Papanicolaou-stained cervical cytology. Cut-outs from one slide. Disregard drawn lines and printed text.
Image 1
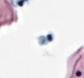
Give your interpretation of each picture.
Trichomonas vaginalis. Category: organism.
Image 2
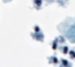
Trichomonas vaginalis. Category: organism.
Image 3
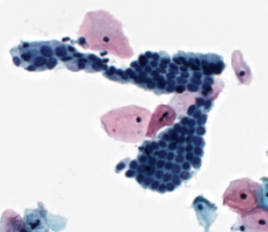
Endocervical cell(s). Category: normal cellular component.
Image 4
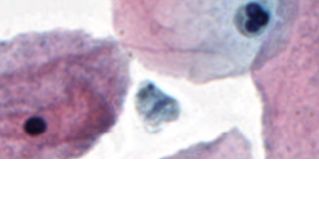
The finding here is Trichomonas vaginalis.
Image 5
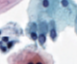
Seen here: endocervical cell(s) (category: normal cellular component).
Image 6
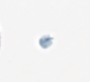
This shows Trichomonas vaginalis.
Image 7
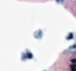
Read as Trichomonas vaginalis.
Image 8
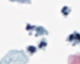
Trichomonas vaginalis. Category: organism.